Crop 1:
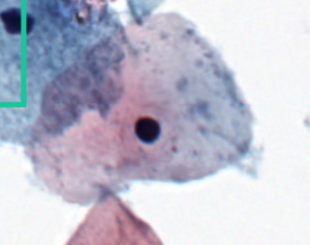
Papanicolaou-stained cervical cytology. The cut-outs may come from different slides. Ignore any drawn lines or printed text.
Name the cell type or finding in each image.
This shows Gardnerella vaginalis (shift in flora suggestive of bacterial vaginosis).
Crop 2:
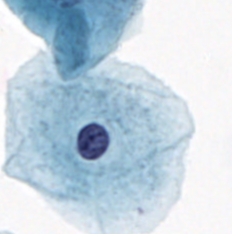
The finding here is intermediate squamous cell(s).
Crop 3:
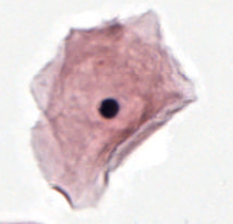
Seen here: superficial squamous cell(s) (category: normal cellular component).
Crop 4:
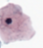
Superficial squamous cell(s).
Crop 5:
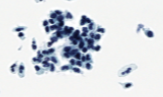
Read as polymorphonuclear neutrophil(s).